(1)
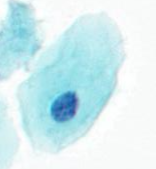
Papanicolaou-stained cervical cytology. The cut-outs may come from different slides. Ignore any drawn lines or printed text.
Interpretation: intermediate squamous cell(s).
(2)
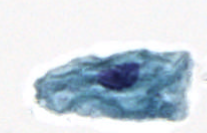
Read as intermediate squamous cell(s).
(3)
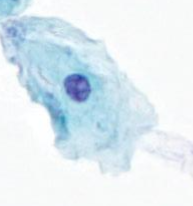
This shows intermediate squamous cell(s).